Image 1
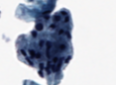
Papanicolaou-stained cervical cytology.
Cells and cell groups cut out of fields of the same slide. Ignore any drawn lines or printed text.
Finding: endocervical glandular cell(s)
Category: normal cellular component
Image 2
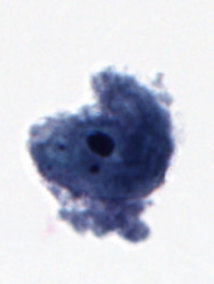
Finding: Gardnerella vaginalis (shift in flora suggestive of bacterial vaginosis)
Category: organism
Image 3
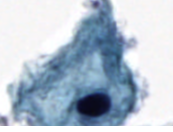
Finding: intermediate squamous cell(s)
Category: normal cellular component
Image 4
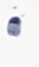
Finding: endocervical glandular cell(s)
Category: normal cellular component
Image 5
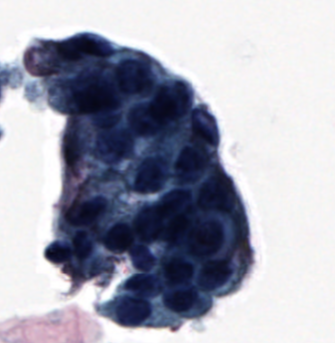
Finding: endocervical glandular cell(s)
Category: normal cellular component
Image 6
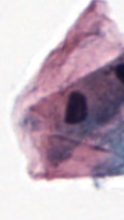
Finding: superficial squamous cell(s)
Category: normal cellular component